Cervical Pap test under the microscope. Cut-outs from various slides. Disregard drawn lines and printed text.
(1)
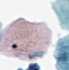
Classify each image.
Read as superficial squamous cell(s).
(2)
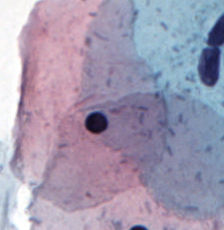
Superficial squamous cell(s).